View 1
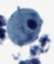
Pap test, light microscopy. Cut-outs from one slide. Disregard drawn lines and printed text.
Finding: intermediate squamous cell(s)
Category: normal cellular component
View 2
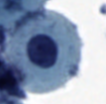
Finding: parabasal cell(s)
Category: normal cellular component
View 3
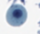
Finding: parabasal cell(s)
Category: normal cellular component
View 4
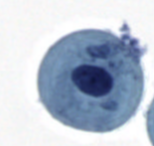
Finding: parabasal cell(s)
Category: normal cellular component
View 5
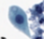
Finding: squamous metaplasia
Category: non-neoplastic finding
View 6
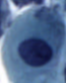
Finding: parabasal cell(s)
Category: normal cellular component